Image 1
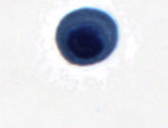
Cervical Pap test under the microscope.
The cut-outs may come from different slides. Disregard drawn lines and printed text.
Read as parabasal cell(s).
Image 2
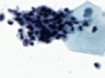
Polymorphonuclear neutrophil(s).
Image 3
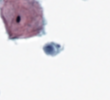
This shows Trichomonas vaginalis.
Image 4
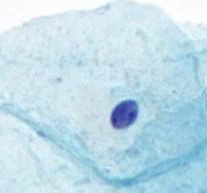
Intermediate squamous cell(s). Category: normal cellular component.
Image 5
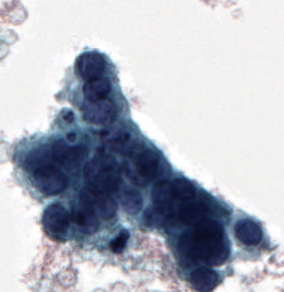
This shows adenocarcinoma, not otherwise specified.
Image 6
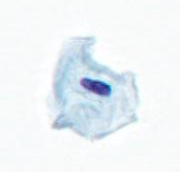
The finding here is intermediate squamous cell(s).
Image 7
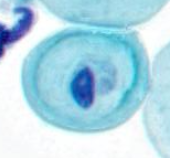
Intermediate squamous cell(s). Category: normal cellular component.
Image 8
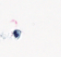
Interpretation: polymorphonuclear neutrophil(s).